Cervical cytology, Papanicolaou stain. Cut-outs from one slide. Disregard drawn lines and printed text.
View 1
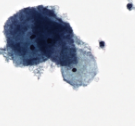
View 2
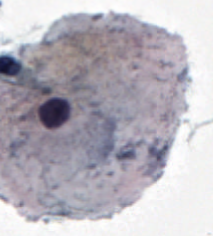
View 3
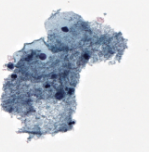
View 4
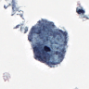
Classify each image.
View 1: Gardnerella vaginalis (shift in flora suggestive of bacterial vaginosis)
View 2: superficial squamous cell(s)
View 3: Gardnerella vaginalis (shift in flora suggestive of bacterial vaginosis)
View 4: Gardnerella vaginalis (shift in flora suggestive of bacterial vaginosis)